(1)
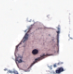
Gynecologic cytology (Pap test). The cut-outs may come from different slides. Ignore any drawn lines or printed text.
This shows superficial squamous cell(s).
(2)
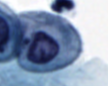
Interpretation: squamous metaplasia.
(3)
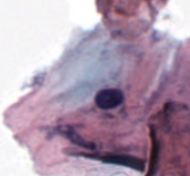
This shows superficial squamous cell(s).
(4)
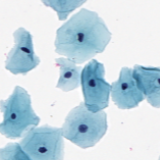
This shows intermediate squamous cell(s).
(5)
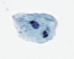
Intermediate squamous cell(s). Category: normal cellular component.
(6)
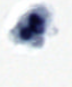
Interpretation: neutrophil(s).
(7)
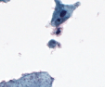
Trichomonas vaginalis. Category: organism.
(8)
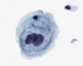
Seen here: low-grade squamous intraepithelial lesion (LSIL) (category: epithelial cell abnormality, squamous).